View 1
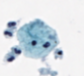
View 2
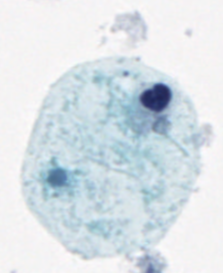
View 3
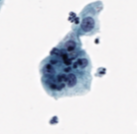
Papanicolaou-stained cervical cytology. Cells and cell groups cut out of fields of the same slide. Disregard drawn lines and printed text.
View 1: intermediate squamous cell(s)
View 2: superficial squamous cell(s)
View 3: intermediate squamous cell(s)